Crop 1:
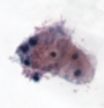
Papanicolaou-stained cervical cytology.
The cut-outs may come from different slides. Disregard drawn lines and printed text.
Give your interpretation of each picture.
This shows Gardnerella vaginalis.
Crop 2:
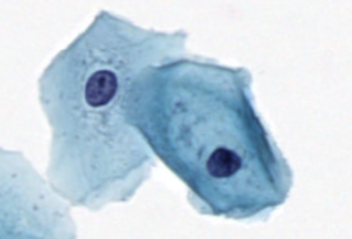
Seen here: intermediate squamous cell(s) (category: normal cellular component).
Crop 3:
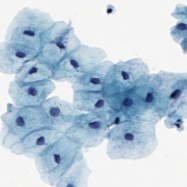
Seen here: intermediate squamous cell(s) (category: normal cellular component).
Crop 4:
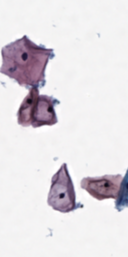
Superficial squamous cell(s).
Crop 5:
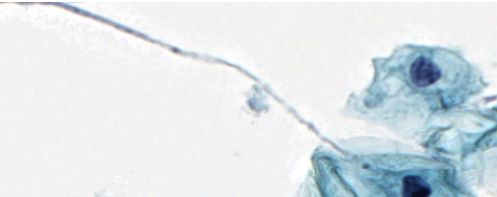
Read as Candida spp.